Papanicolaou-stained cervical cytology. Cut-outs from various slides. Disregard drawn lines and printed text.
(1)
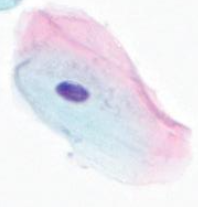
Finding: superficial squamous cell(s)
Category: normal cellular component
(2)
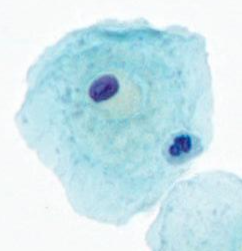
Finding: intermediate squamous cell(s)
Category: normal cellular component
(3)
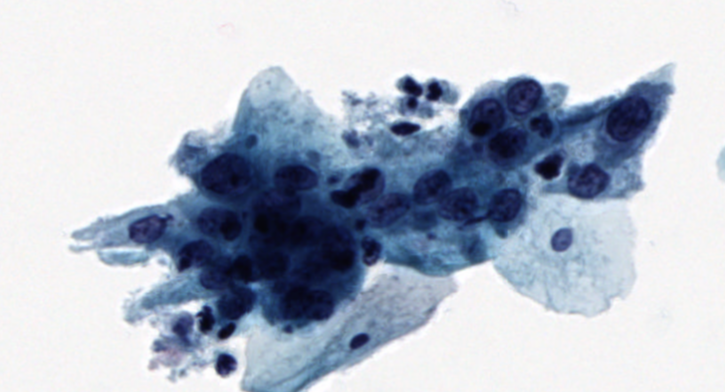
Finding: squamous cell(s) with repair
Category: non-neoplastic finding
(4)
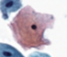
Finding: superficial squamous cell(s)
Category: normal cellular component
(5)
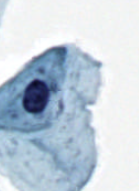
Finding: intermediate squamous cell(s)
Category: normal cellular component
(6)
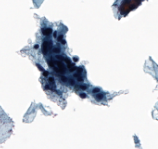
Finding: ASC-US
Category: epithelial cell abnormality, squamous